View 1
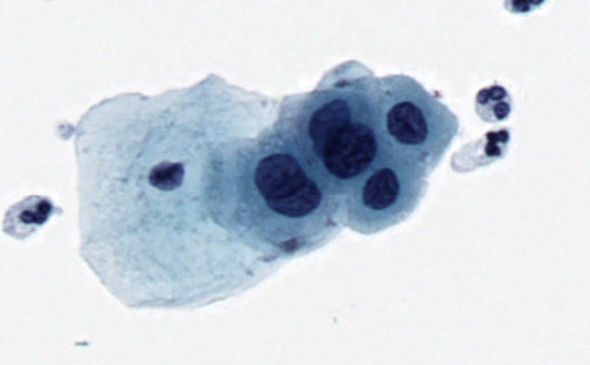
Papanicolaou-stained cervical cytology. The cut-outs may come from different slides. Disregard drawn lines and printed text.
Finding: ASC-H
Category: epithelial cell abnormality, squamous
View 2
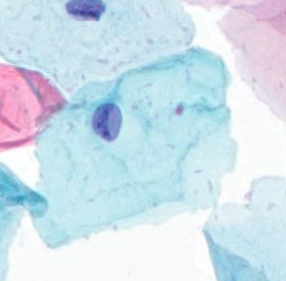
Finding: intermediate squamous cell(s)
Category: normal cellular component